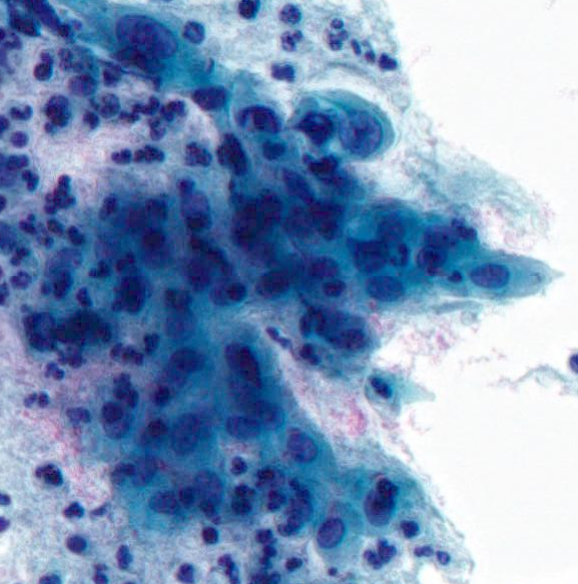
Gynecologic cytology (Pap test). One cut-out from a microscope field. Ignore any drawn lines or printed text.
{"finding": "HSIL", "category": "epithelial cell abnormality, squamous"}